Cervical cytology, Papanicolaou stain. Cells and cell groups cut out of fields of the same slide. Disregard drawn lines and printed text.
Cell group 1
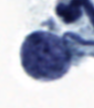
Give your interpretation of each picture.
High-grade squamous intraepithelial lesion (HSIL). Category: epithelial cell abnormality, squamous.
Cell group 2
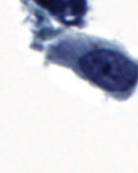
The finding here is high-grade squamous intraepithelial lesion (HSIL).
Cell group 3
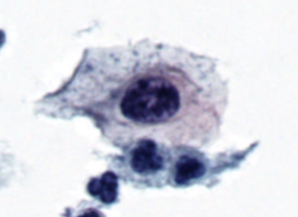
Seen here: LSIL (category: epithelial cell abnormality, squamous).
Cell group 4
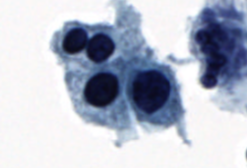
This shows high-grade squamous intraepithelial lesion (HSIL).
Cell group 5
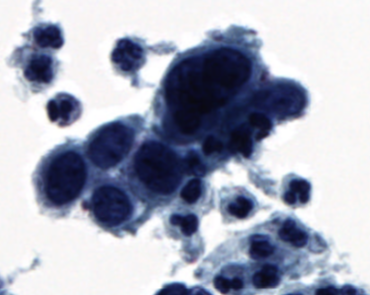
The finding here is high-grade squamous intraepithelial lesion (HSIL).